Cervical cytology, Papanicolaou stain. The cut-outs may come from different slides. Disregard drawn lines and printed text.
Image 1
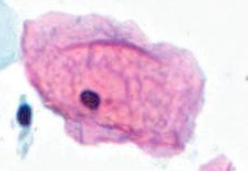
Superficial squamous cell(s). Category: normal cellular component.
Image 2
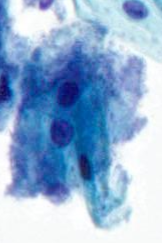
The finding here is shift in flora suggestive of bacterial vaginosis.
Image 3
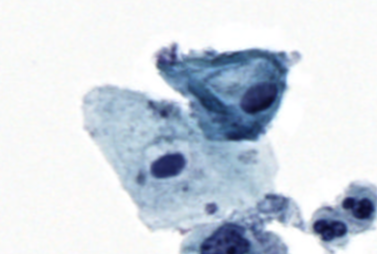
Intermediate squamous cell(s).
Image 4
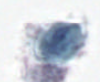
Read as Trichomonas vaginalis.
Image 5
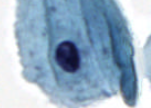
Read as intermediate squamous cell(s).